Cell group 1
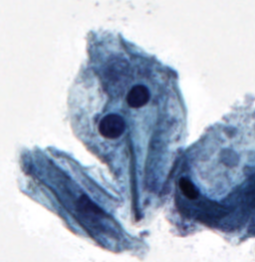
Cervical Pap test under the microscope.
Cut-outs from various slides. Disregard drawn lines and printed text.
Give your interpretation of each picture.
Read as intermediate squamous cell(s).
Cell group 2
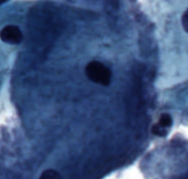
Seen here: Gardnerella vaginalis (category: organism).
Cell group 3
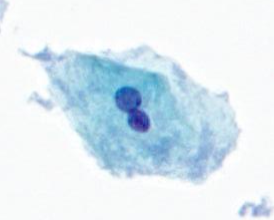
Interpretation: Gardnerella vaginalis.
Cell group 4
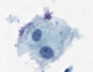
Squamous metaplasia.
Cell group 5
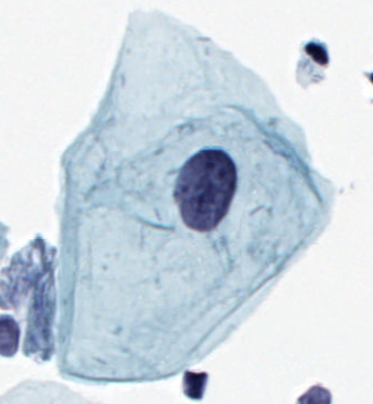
Seen here: intermediate squamous cell(s) (category: normal cellular component).